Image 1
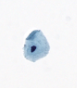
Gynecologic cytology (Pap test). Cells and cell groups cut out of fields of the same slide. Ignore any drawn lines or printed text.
Intermediate squamous cell(s).
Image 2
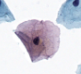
Superficial squamous cell(s). Category: normal cellular component.